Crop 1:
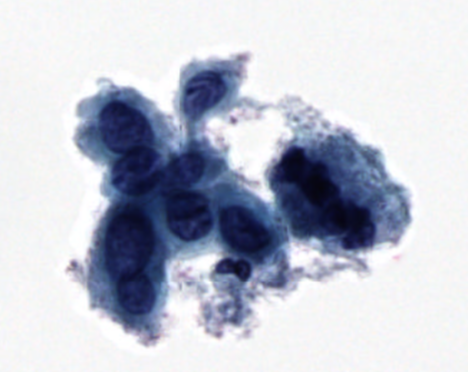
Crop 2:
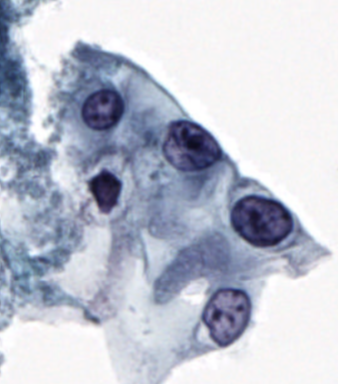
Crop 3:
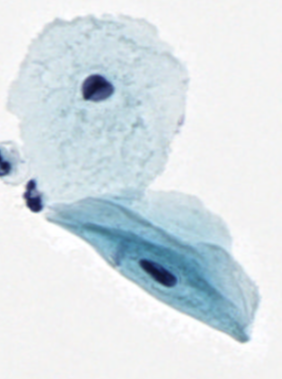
Cervical cytology, Papanicolaou stain.
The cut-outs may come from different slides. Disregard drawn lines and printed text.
Crop 1: high-grade squamous intraepithelial lesion (HSIL)
Crop 2: atypical squamous cells of undetermined significance (ASC-US)
Crop 3: superficial squamous cell(s)